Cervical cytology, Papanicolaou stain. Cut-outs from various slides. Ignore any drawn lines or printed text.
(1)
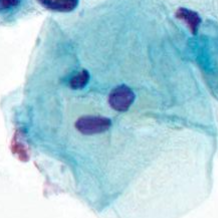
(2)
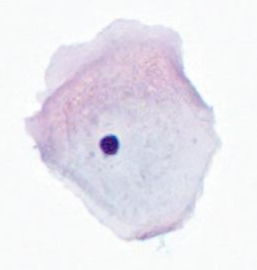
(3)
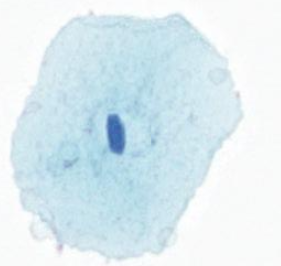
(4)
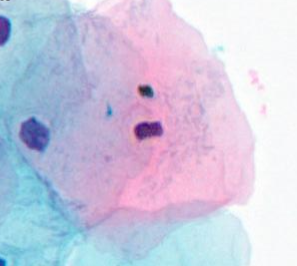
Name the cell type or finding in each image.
Image 1: intermediate squamous cell(s)
Image 2: superficial squamous cell(s)
Image 3: superficial squamous cell(s)
Image 4: superficial squamous cell(s)